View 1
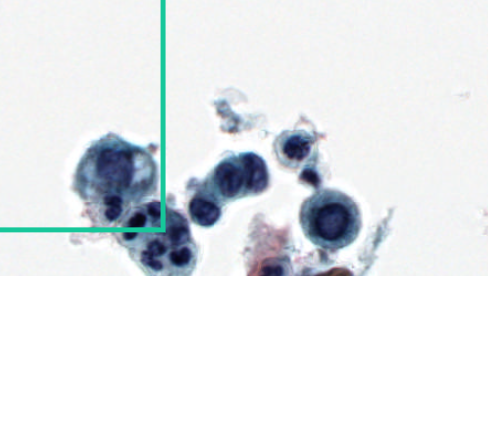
Gynecologic cytology (Pap test).
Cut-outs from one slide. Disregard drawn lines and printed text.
{"finding": "HSIL", "category": "epithelial cell abnormality, squamous"}
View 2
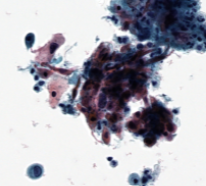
{"finding": "squamous cell carcinoma", "category": "epithelial cell abnormality, squamous"}